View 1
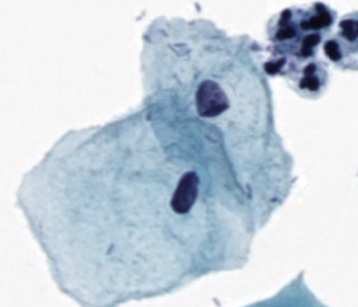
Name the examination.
Pap test, light microscopy.
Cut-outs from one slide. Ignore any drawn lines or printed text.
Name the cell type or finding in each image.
This shows intermediate squamous cell(s).
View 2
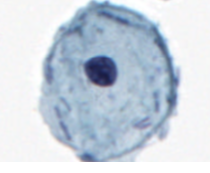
Intermediate squamous cell(s). Category: normal cellular component.
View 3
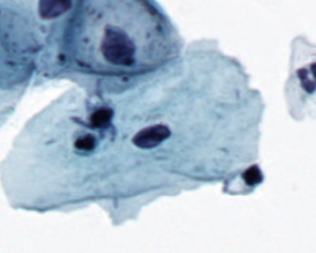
Interpretation: superficial squamous cell(s).
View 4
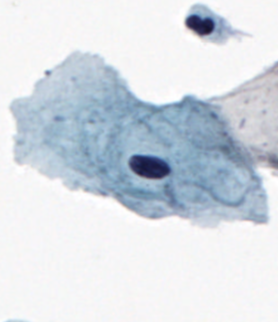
Interpretation: intermediate squamous cell(s).